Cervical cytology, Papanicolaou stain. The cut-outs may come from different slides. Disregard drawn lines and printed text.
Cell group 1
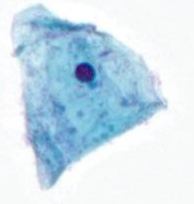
Finding: superficial squamous cell(s)
Category: normal cellular component
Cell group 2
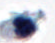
Finding: polymorphonuclear neutrophil(s)
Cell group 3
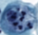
Finding: ASC-US
Category: epithelial cell abnormality, squamous
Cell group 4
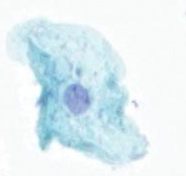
Finding: intermediate squamous cell(s)
Category: normal cellular component